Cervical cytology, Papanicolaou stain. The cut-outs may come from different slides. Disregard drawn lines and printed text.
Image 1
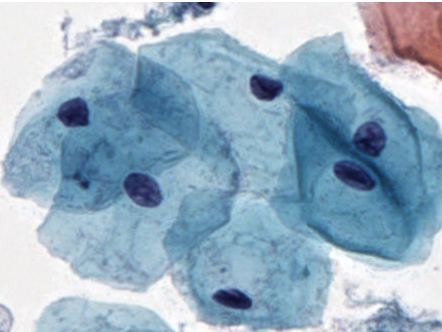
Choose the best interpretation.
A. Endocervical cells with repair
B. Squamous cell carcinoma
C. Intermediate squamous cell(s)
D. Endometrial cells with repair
C. Intermediate squamous cell(s)
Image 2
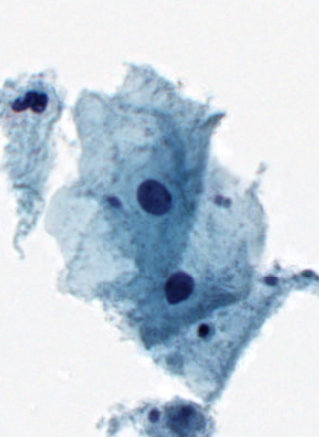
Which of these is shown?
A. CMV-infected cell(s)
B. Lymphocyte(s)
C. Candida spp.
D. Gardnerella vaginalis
D. Gardnerella vaginalis